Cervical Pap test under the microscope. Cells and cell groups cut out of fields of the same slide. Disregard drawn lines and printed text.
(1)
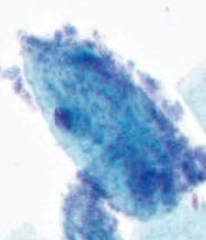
Interpretation: Gardnerella vaginalis.
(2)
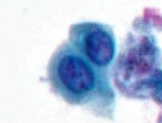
ASC-H.